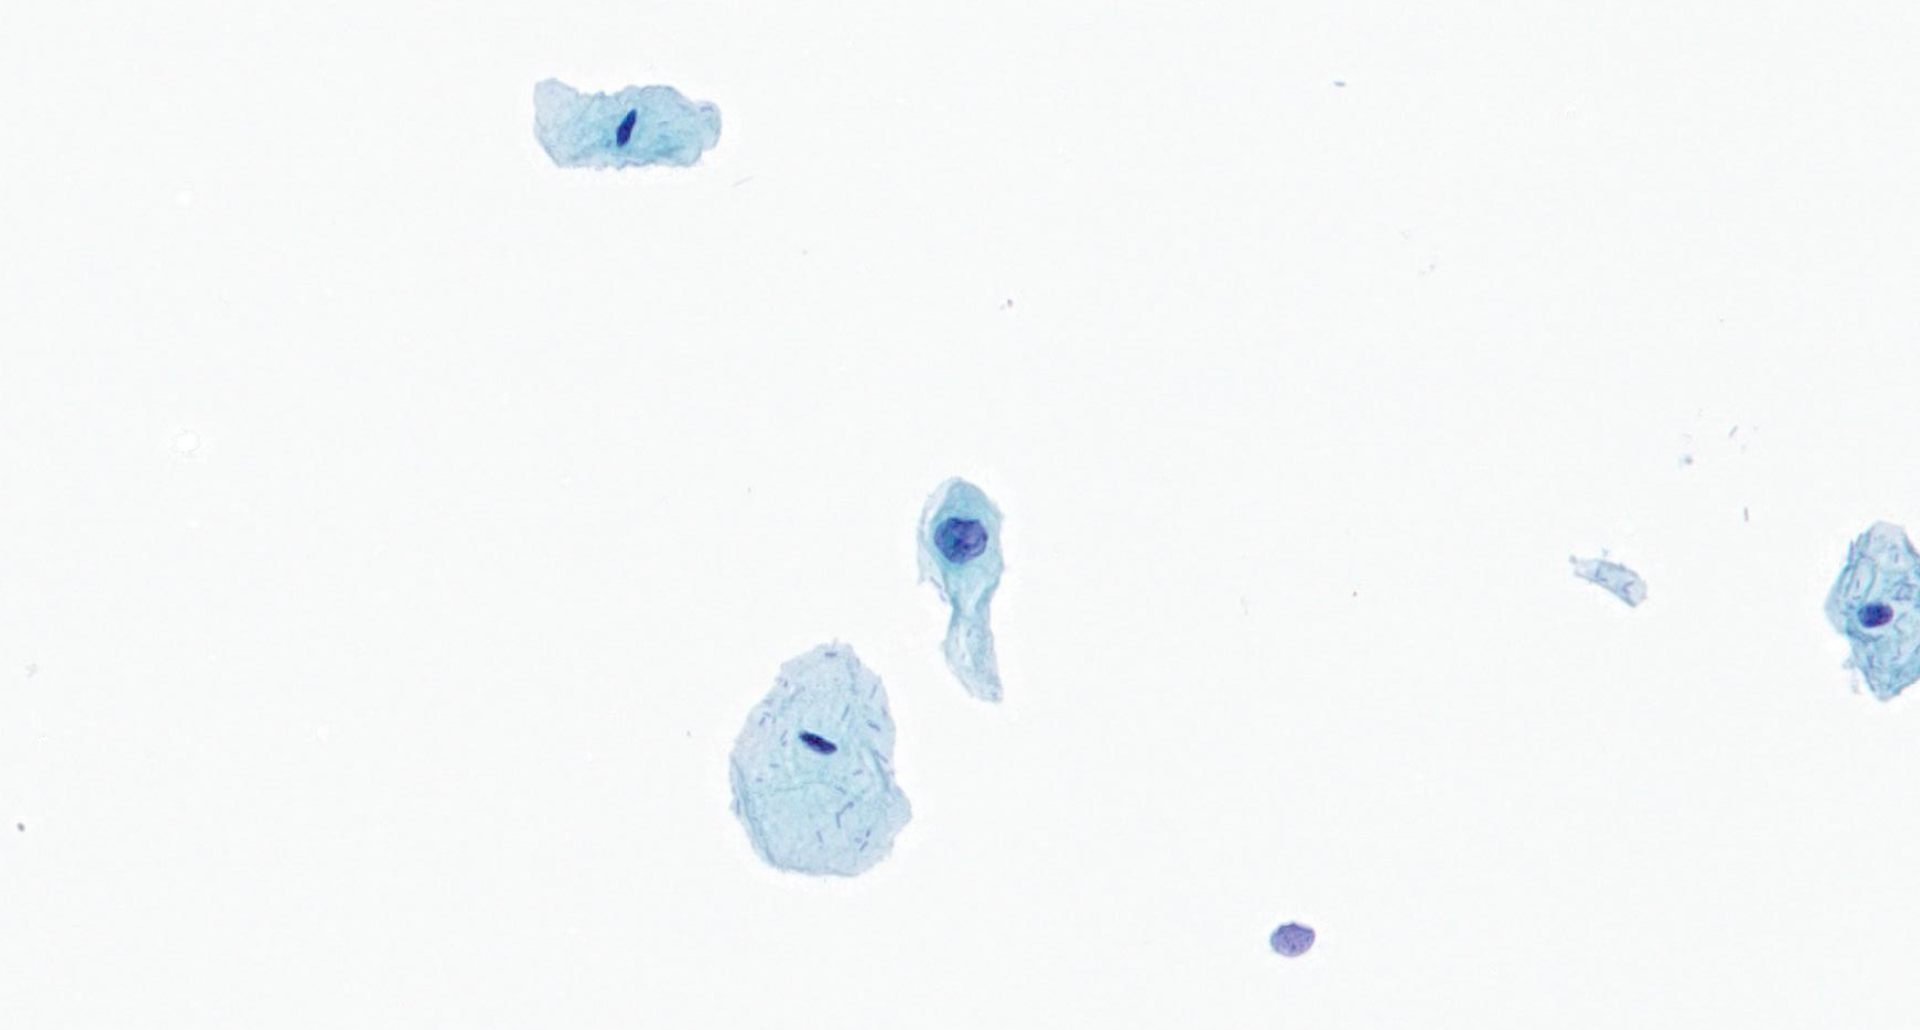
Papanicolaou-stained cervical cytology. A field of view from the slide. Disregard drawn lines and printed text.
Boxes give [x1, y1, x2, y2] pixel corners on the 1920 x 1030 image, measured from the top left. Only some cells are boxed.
1. Superficial squamous cell(s): [505, 66, 747, 207]
2. Superficial squamous cell(s): [698, 632, 951, 945]
3. ASC-US: [906, 467, 1030, 713]
4. Lymphocyte(s): [1245, 893, 1331, 978]